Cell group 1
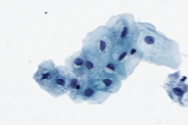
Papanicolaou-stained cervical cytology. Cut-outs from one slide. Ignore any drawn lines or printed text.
Interpretation: atypical squamous cells of undetermined significance (ASC-US).
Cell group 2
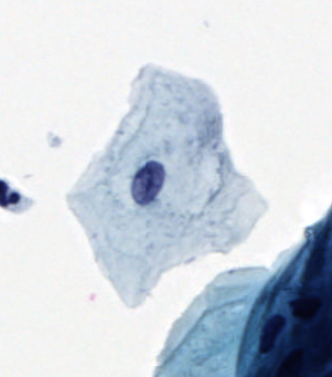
The finding here is intermediate squamous cell(s).
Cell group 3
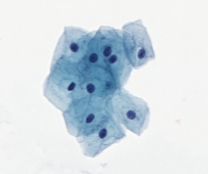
Seen here: intermediate squamous cell(s) (category: normal cellular component).
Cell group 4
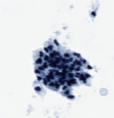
Interpretation: neutrophil(s).
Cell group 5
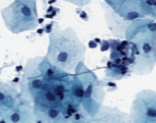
Seen here: fungal organisms morphologically consistent with Candida spp. (category: organism).
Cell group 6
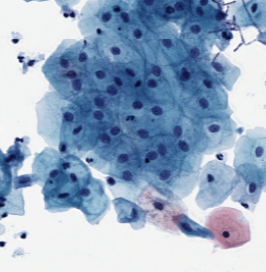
Fungal organisms morphologically consistent with Candida spp.